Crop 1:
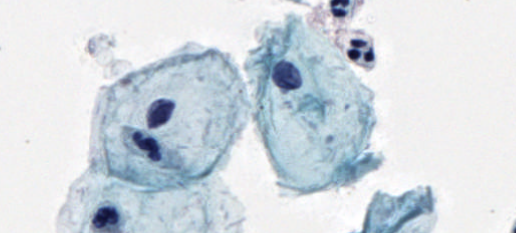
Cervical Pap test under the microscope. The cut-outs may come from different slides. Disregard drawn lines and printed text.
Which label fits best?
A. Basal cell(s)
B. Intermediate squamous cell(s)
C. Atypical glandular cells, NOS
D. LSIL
B. Intermediate squamous cell(s)
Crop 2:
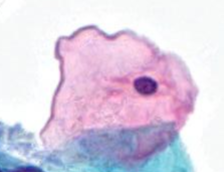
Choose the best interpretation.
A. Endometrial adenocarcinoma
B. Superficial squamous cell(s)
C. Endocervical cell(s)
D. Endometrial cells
B. Superficial squamous cell(s)
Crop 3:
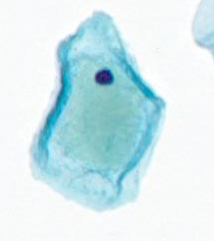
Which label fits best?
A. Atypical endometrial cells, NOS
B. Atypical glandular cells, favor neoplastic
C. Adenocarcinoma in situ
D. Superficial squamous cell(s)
D. Superficial squamous cell(s)